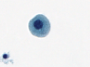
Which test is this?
Pap test, light microscopy.
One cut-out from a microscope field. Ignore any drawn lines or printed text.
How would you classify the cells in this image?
Interpretation: parabasal cell(s).